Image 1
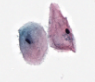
Gynecologic cytology (Pap test).
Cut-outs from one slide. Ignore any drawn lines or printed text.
Seen here: superficial squamous cell(s) (category: normal cellular component).
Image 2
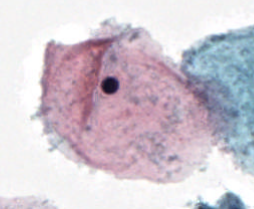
Read as superficial squamous cell(s).
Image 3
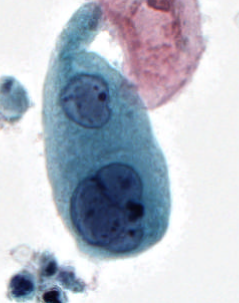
Interpretation: HSV-infected cell(s).
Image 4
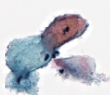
The finding here is intermediate squamous cell(s).